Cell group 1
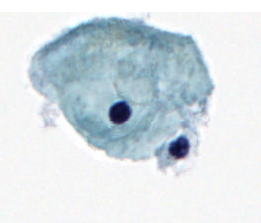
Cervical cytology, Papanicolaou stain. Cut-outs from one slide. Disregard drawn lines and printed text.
Interpretation: superficial squamous cell(s).
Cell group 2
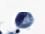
HSIL. Category: epithelial cell abnormality, squamous.
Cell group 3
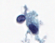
Read as low-grade squamous intraepithelial lesion (LSIL).
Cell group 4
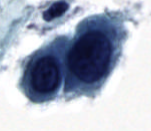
This shows HSIL.
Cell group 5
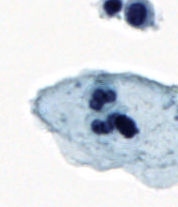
Seen here: superficial squamous cell(s) (category: normal cellular component).
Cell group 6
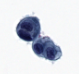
Interpretation: HSIL.